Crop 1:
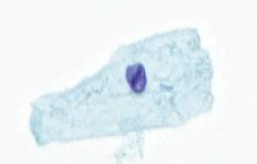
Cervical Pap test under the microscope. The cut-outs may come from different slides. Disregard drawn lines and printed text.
{"finding": "intermediate squamous cell(s)", "category": "normal cellular component"}
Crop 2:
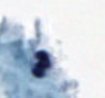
{"finding": "neutrophil(s)"}
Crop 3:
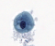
{"finding": "parabasal cell(s)", "category": "normal cellular component"}
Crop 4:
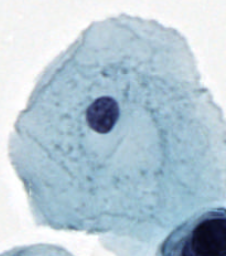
{"finding": "intermediate squamous cell(s)", "category": "normal cellular component"}
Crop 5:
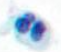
{"finding": "neutrophil(s)"}
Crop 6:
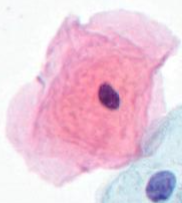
{"finding": "superficial squamous cell(s)", "category": "normal cellular component"}
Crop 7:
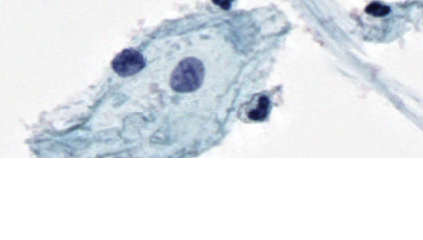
{"finding": "intermediate squamous cell(s)", "category": "normal cellular component"}
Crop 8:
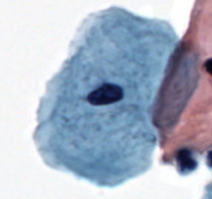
{"finding": "intermediate squamous cell(s)", "category": "normal cellular component"}